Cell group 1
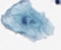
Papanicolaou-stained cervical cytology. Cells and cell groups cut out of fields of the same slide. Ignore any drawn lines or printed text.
Intermediate squamous cell(s). Category: normal cellular component.
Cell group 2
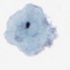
Superficial squamous cell(s).
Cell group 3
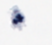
Polymorphonuclear neutrophil(s).
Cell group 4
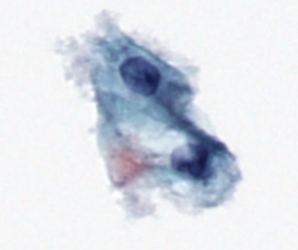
This shows intermediate squamous cell(s).